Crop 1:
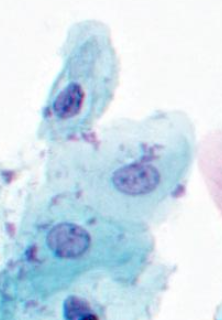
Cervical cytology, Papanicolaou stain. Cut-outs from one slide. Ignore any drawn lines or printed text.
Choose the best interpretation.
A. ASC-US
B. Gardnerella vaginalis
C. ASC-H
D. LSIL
A. ASC-US
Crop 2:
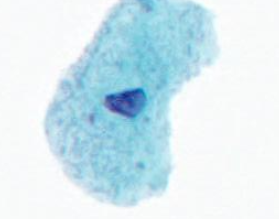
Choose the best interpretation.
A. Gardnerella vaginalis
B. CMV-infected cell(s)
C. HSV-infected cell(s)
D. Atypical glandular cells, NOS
A. Gardnerella vaginalis
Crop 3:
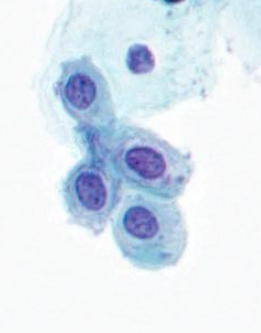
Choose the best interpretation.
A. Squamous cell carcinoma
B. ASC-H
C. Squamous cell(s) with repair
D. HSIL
B. ASC-H